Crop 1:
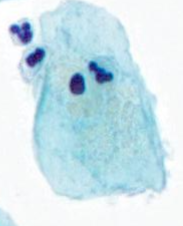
Papanicolaou-stained cervical cytology.
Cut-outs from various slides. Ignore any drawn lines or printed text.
{"finding": "superficial squamous cell(s)", "category": "normal cellular component"}
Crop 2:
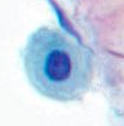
{"finding": "squamous metaplasia", "category": "non-neoplastic finding"}
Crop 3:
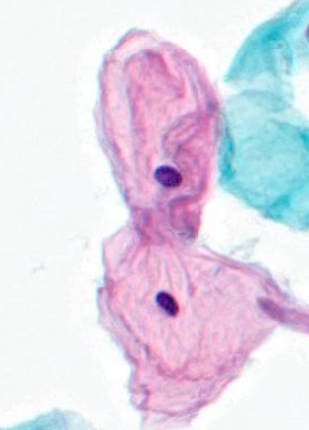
{"finding": "superficial squamous cell(s)", "category": "normal cellular component"}